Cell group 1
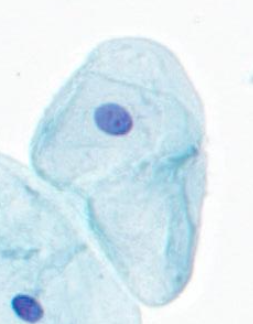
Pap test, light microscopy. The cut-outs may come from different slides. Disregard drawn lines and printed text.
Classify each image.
Intermediate squamous cell(s).
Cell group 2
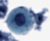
Interpretation: parabasal cell(s).
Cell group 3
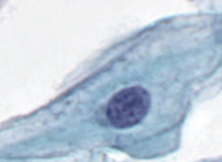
Interpretation: intermediate squamous cell(s).